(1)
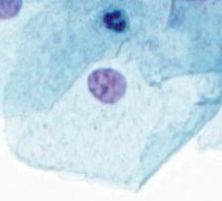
Cervical cytology, Papanicolaou stain.
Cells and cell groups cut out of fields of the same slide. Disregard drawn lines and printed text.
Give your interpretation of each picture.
Read as intermediate squamous cell(s).
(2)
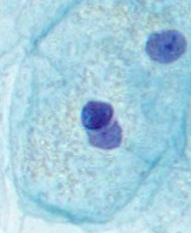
Intermediate squamous cell(s).
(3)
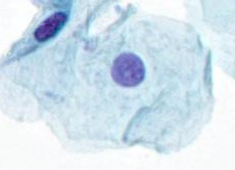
Intermediate squamous cell(s). Category: normal cellular component.
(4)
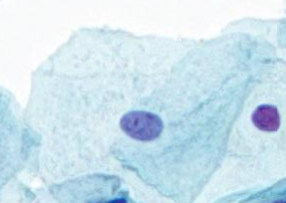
Read as intermediate squamous cell(s).
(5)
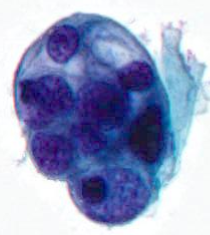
Interpretation: high-grade squamous intraepithelial lesion (HSIL).